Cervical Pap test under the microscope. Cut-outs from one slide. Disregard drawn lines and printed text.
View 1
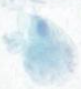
{"finding": "Trichomonas vaginalis", "category": "organism"}
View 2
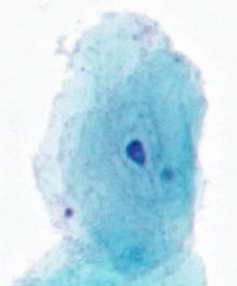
{"finding": "superficial squamous cell(s)", "category": "normal cellular component"}
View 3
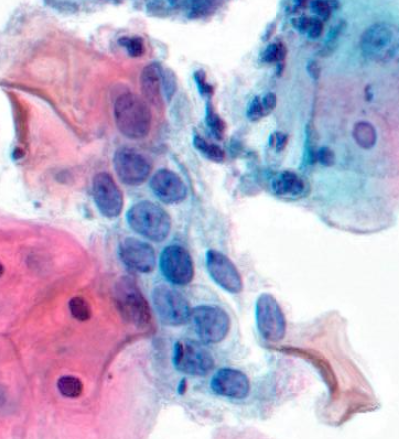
{"finding": "endocervical cell(s)", "category": "normal cellular component"}
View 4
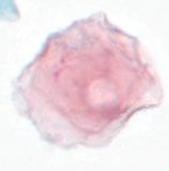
{"finding": "superficial squamous cell(s)", "category": "normal cellular component"}